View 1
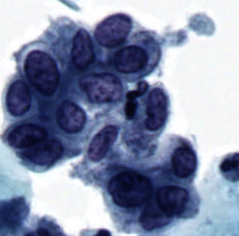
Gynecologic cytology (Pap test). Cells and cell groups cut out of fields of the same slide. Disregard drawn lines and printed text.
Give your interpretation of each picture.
Interpretation: high-grade squamous intraepithelial lesion (HSIL).
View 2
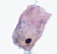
Interpretation: superficial squamous cell(s).
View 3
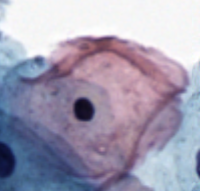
Seen here: superficial squamous cell(s) (category: normal cellular component).
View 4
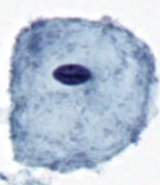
This shows intermediate squamous cell(s).
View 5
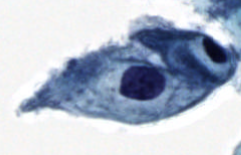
The finding here is LSIL.
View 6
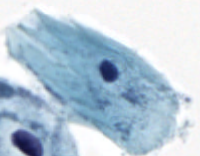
This shows intermediate squamous cell(s).
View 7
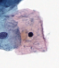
Interpretation: superficial squamous cell(s).
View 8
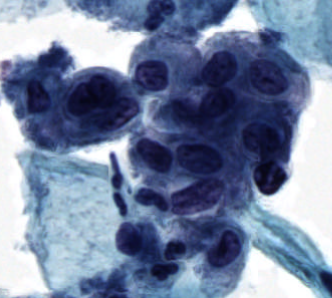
Read as high-grade squamous intraepithelial lesion (HSIL).